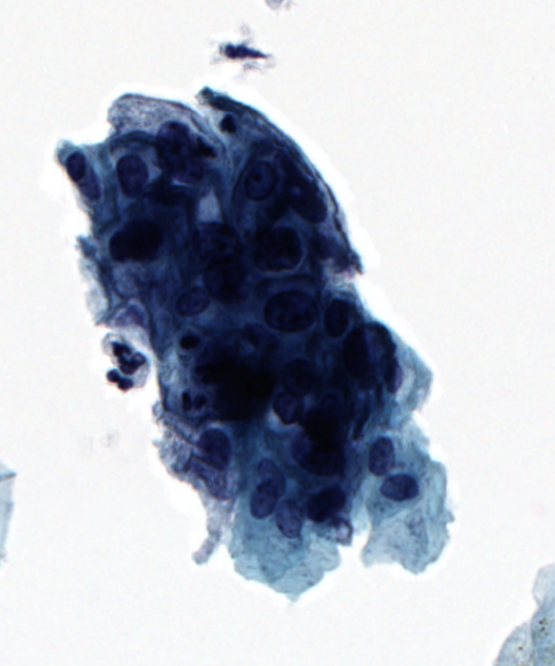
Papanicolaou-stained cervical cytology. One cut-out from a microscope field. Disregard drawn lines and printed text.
Finding: low-grade squamous intraepithelial lesion (LSIL)
Category: epithelial cell abnormality, squamous